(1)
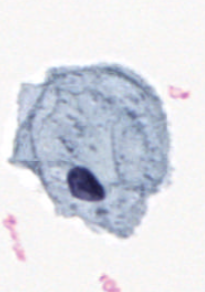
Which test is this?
Cervical Pap test under the microscope.
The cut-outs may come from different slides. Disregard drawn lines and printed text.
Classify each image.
Read as intermediate squamous cell(s).
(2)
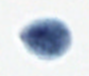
Seen here: Trichomonas vaginalis (category: organism).
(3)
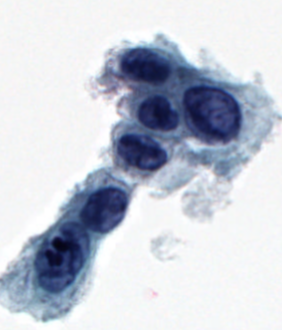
Seen here: high-grade squamous intraepithelial lesion (HSIL) (category: epithelial cell abnormality, squamous).
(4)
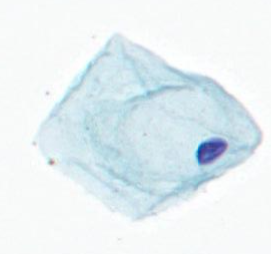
Read as intermediate squamous cell(s).
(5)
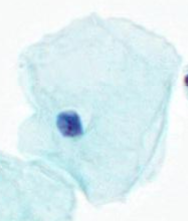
The finding here is intermediate squamous cell(s).
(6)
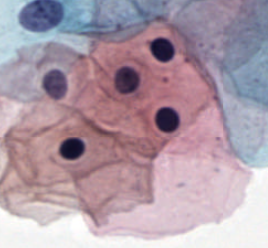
Superficial squamous cell(s).
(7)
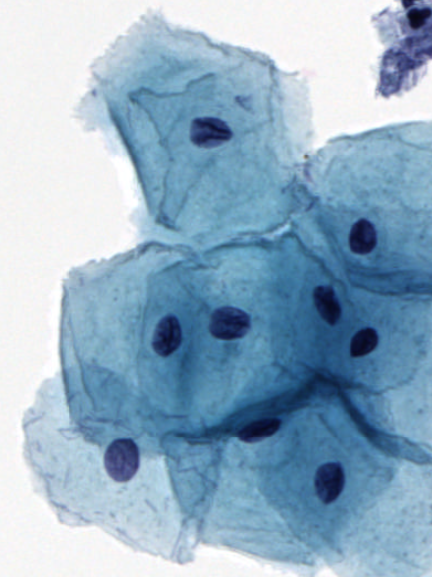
This shows intermediate squamous cell(s).
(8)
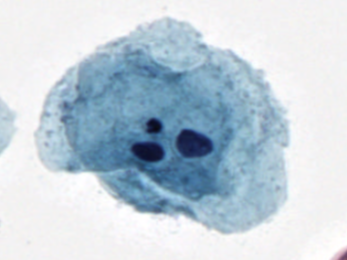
Intermediate squamous cell(s).